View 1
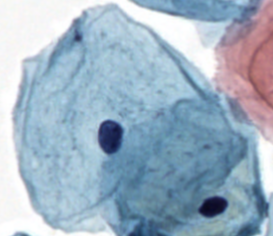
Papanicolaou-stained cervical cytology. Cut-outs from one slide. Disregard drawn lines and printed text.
{"finding": "intermediate squamous cell(s)", "category": "normal cellular component"}
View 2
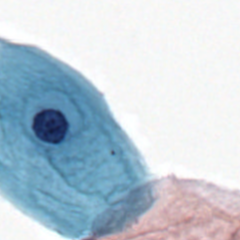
{"finding": "intermediate squamous cell(s)", "category": "normal cellular component"}
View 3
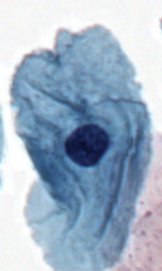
{"finding": "ASC-US", "category": "epithelial cell abnormality, squamous"}
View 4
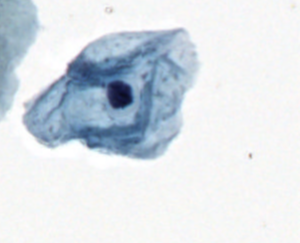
{"finding": "intermediate squamous cell(s)", "category": "normal cellular component"}
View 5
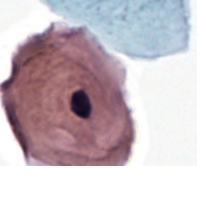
{"finding": "superficial squamous cell(s)", "category": "normal cellular component"}